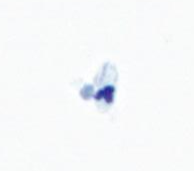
Gynecologic cytology (Pap test).
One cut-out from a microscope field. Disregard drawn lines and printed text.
Interpretation: neutrophil(s).